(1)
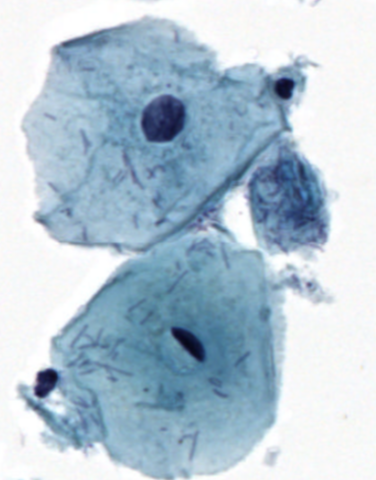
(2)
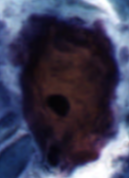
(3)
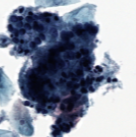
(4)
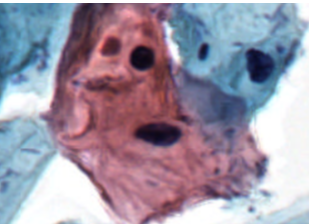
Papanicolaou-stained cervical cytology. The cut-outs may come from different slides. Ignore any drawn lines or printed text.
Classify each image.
Image 1: intermediate squamous cell(s)
Image 2: Gardnerella vaginalis
Image 3: squamous cell(s) with repair
Image 4: superficial squamous cell(s)